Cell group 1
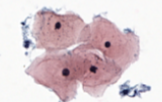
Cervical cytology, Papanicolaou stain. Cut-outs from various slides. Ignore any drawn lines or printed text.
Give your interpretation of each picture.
Seen here: superficial squamous cell(s) (category: normal cellular component).
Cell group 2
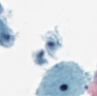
This shows Trichomonas vaginalis.
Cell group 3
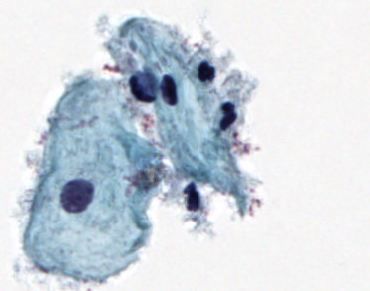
Seen here: intermediate squamous cell(s) (category: normal cellular component).
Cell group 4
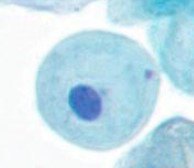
The finding here is intermediate squamous cell(s).
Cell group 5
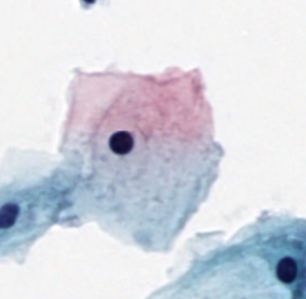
Read as Gardnerella vaginalis (shift in flora suggestive of bacterial vaginosis).
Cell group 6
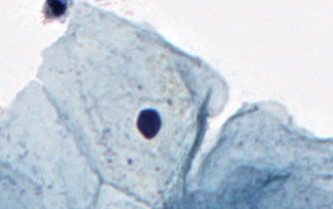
This shows intermediate squamous cell(s).
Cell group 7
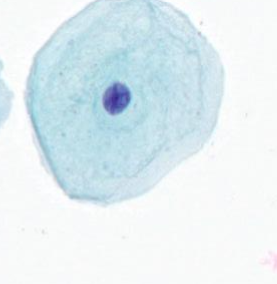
Read as intermediate squamous cell(s).
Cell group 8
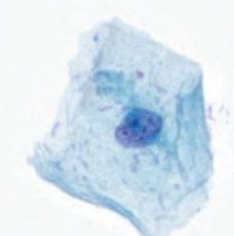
Interpretation: intermediate squamous cell(s).